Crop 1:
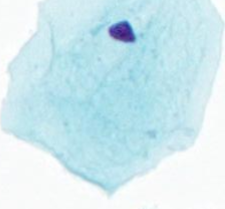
Cervical cytology, Papanicolaou stain.
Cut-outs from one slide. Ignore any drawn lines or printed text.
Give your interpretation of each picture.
The finding here is superficial squamous cell(s).
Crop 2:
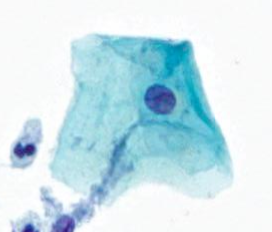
Seen here: intermediate squamous cell(s) (category: normal cellular component).
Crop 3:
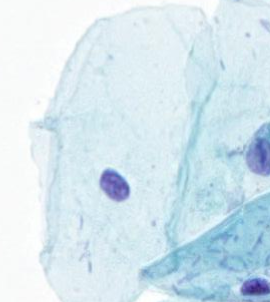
Seen here: intermediate squamous cell(s) (category: normal cellular component).
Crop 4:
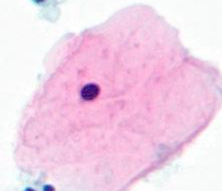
Superficial squamous cell(s). Category: normal cellular component.
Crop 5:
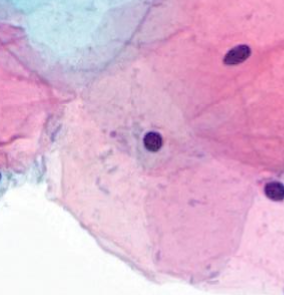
Superficial squamous cell(s). Category: normal cellular component.